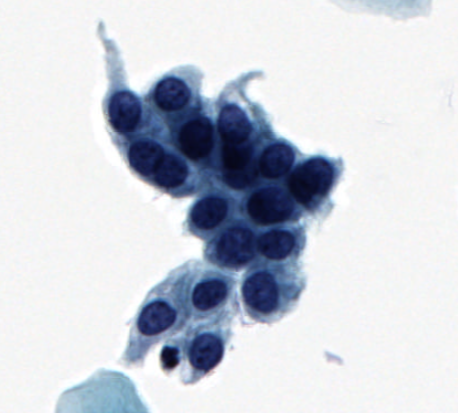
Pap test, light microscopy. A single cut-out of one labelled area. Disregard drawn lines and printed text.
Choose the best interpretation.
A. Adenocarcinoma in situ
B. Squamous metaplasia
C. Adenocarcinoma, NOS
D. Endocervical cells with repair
B. Squamous metaplasia